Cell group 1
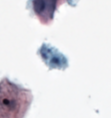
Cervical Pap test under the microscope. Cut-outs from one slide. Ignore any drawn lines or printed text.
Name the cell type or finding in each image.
Seen here: Trichomonas vaginalis (category: organism).
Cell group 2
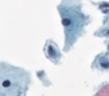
Read as Trichomonas vaginalis.
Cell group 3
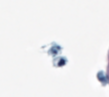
Interpretation: Trichomonas vaginalis.